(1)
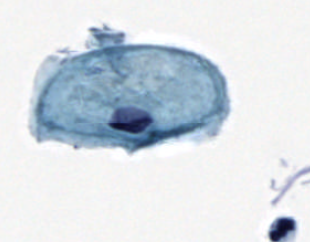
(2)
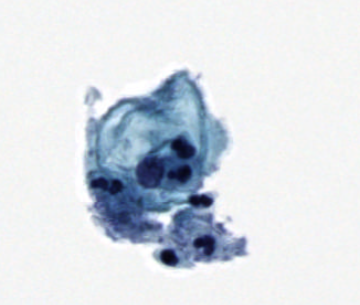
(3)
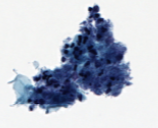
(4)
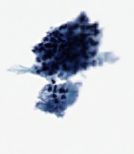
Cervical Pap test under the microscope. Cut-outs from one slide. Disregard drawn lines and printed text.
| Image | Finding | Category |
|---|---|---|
| 1 | atypical squamous cells of undetermined significance (ASC-US) | epithelial cell abnormality, squamous |
| 2 | atypical squamous cells of undetermined significance (ASC-US) | epithelial cell abnormality, squamous |
| 3 | polymorphonuclear neutrophil(s) | - |
| 4 | polymorphonuclear neutrophil(s) | - |